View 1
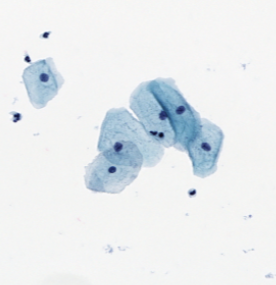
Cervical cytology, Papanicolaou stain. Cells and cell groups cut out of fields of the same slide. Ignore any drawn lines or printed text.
Intermediate squamous cell(s). Category: normal cellular component.
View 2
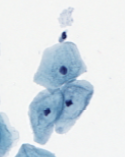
Interpretation: intermediate squamous cell(s).
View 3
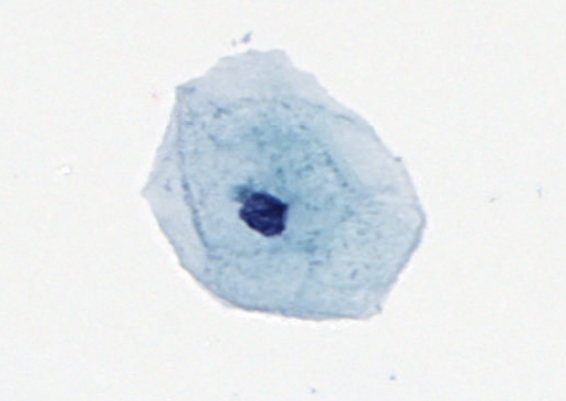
Interpretation: intermediate squamous cell(s).
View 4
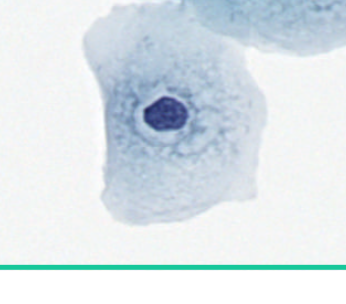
Intermediate squamous cell(s). Category: normal cellular component.
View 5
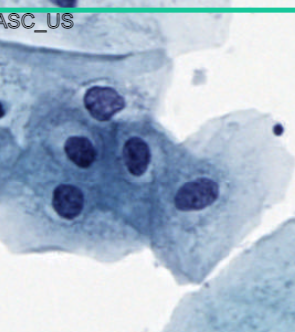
Interpretation: ASC-US.